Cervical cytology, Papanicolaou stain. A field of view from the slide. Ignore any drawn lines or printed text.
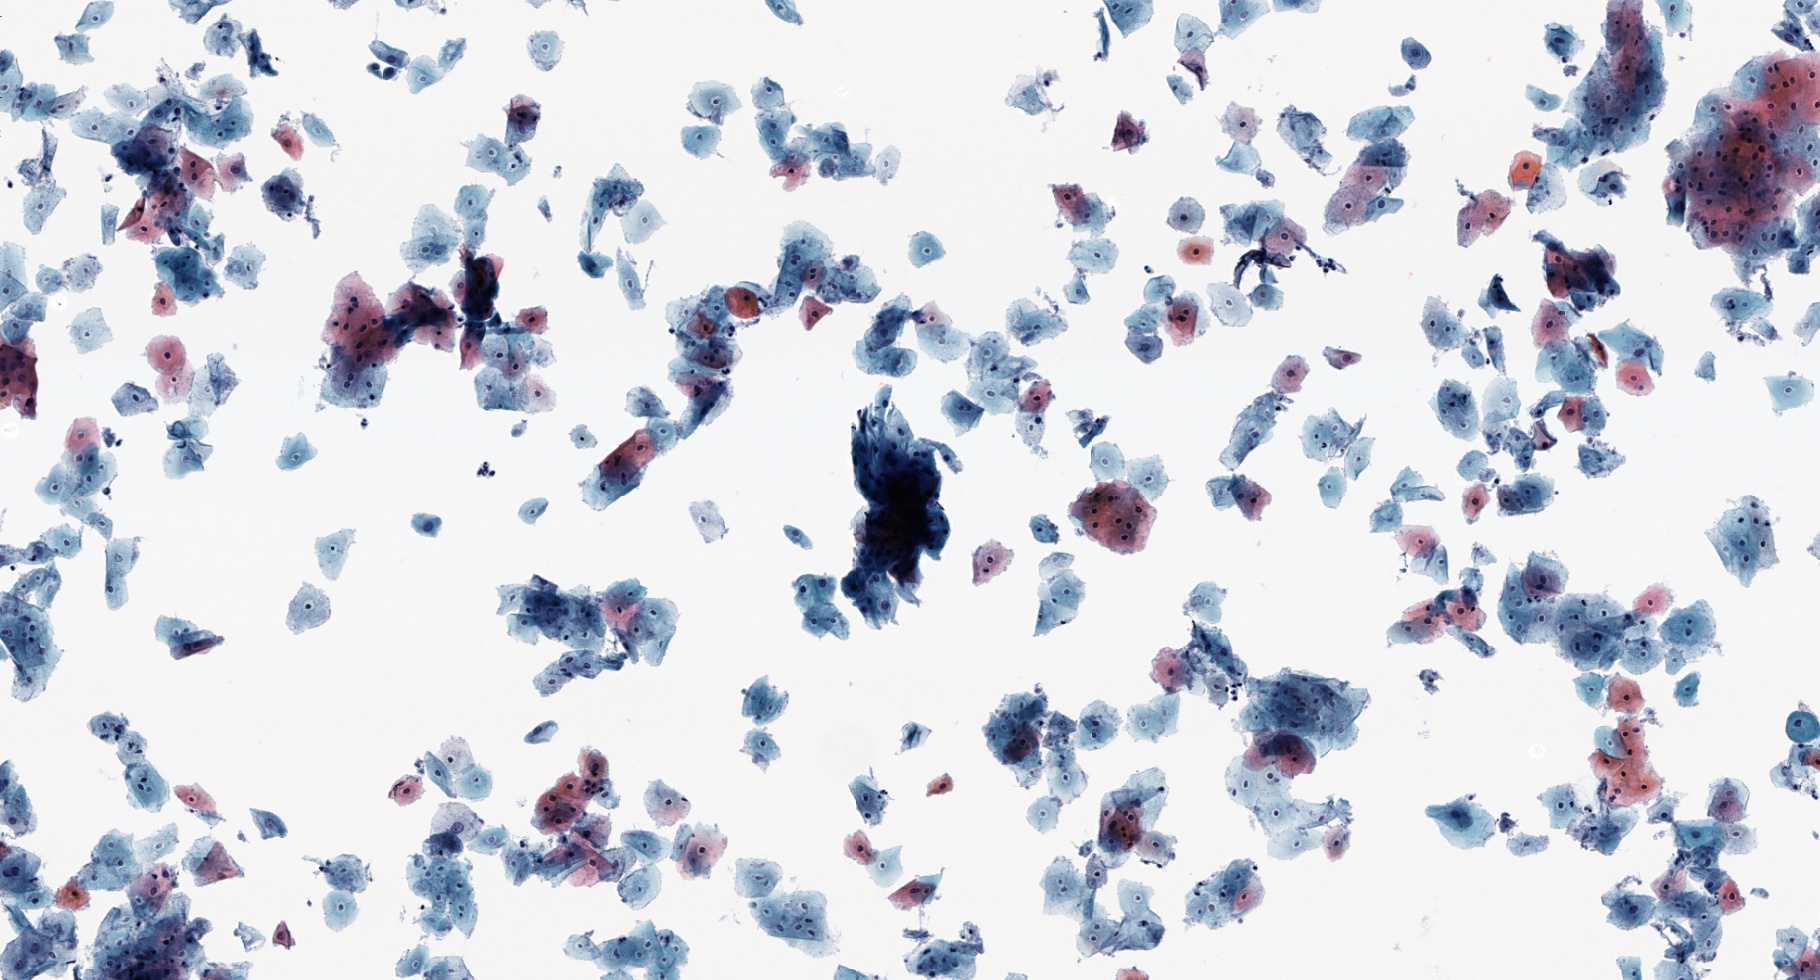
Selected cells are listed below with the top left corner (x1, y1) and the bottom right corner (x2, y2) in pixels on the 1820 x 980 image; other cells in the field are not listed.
Squamous cell(s) with a perinuclear halo at x1=239, y1=545, x2=380, y2=678
Squamous cell(s) with a perinuclear halo at x1=665, y1=55, x2=766, y2=153
Squamous cell(s) with a perinuclear halo at x1=861, y1=202, x2=994, y2=306
Squamous cell(s) with a perinuclear halo at x1=1007, y1=780, x2=1083, y2=853